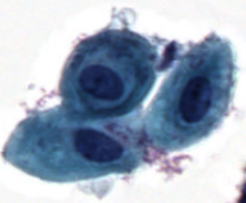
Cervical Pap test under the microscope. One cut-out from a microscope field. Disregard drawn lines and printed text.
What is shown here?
Squamous metaplasia.